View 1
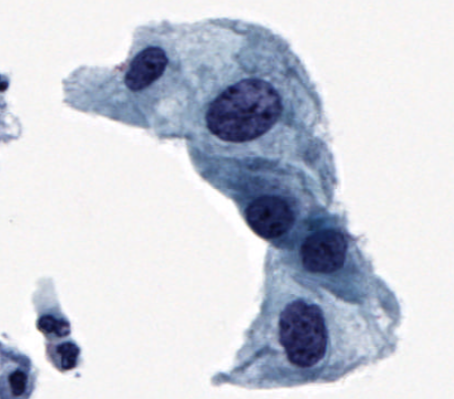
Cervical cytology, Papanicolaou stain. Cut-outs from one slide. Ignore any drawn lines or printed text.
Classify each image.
This shows low-grade squamous intraepithelial lesion (LSIL).
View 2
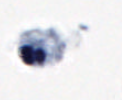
Interpretation: polymorphonuclear neutrophil(s).
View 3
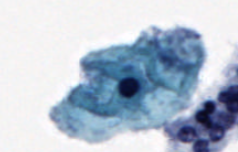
Seen here: shift in flora suggestive of bacterial vaginosis (category: organism).
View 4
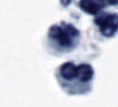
Read as polymorphonuclear neutrophil(s).